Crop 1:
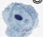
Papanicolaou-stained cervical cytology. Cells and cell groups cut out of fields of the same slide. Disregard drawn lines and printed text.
{"finding": "squamous cell(s) with repair", "category": "non-neoplastic finding"}
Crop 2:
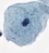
{"finding": "intermediate squamous cell(s)", "category": "normal cellular component"}
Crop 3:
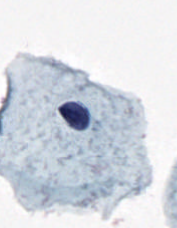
{"finding": "intermediate squamous cell(s)", "category": "normal cellular component"}
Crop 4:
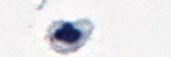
{"finding": "neutrophil(s)"}
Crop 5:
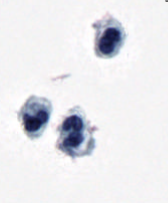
{"finding": "neutrophil(s)"}